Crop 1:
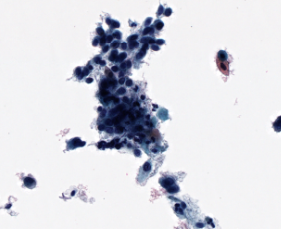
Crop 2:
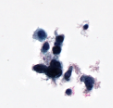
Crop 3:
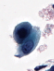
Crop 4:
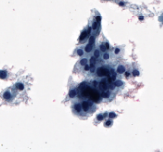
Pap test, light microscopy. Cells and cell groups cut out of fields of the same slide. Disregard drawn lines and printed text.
{"crop_1": "ASC-H", "crop_2": "ASC-H", "crop_3": "HSIL", "crop_4": "ASC-H"}